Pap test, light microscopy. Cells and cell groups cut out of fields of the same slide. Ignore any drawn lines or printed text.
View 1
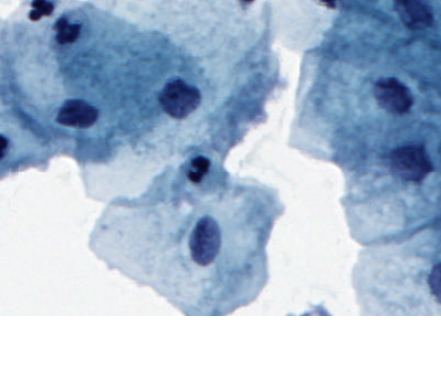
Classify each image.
Intermediate squamous cell(s). Category: normal cellular component.
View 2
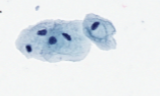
The finding here is intermediate squamous cell(s).
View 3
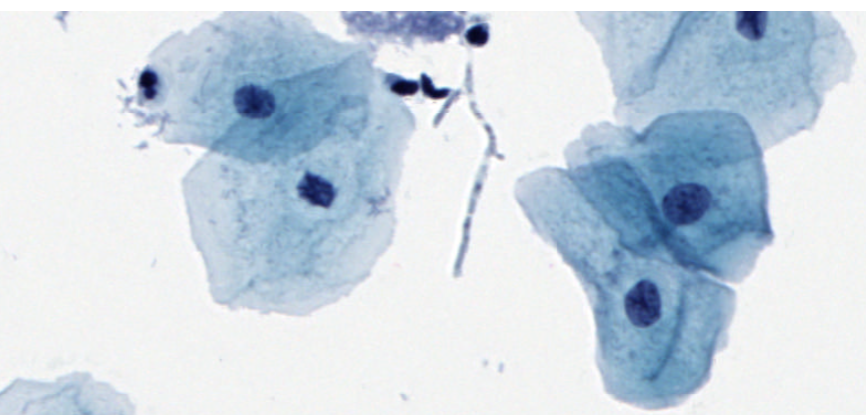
Seen here: Candida spp. (category: organism).
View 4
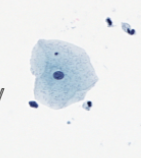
Read as intermediate squamous cell(s).